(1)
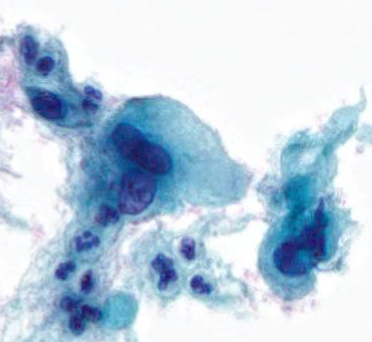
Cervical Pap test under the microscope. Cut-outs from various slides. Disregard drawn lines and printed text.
Read as squamous cell carcinoma (SCC).
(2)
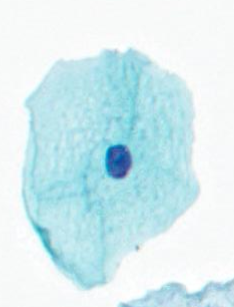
Interpretation: intermediate squamous cell(s).
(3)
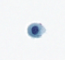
The finding here is parabasal cell(s).
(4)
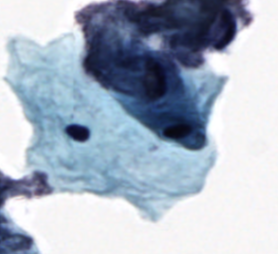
Seen here: superficial squamous cell(s) (category: normal cellular component).
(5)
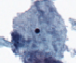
Gardnerella vaginalis. Category: organism.
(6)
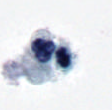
This shows polymorphonuclear neutrophil(s).
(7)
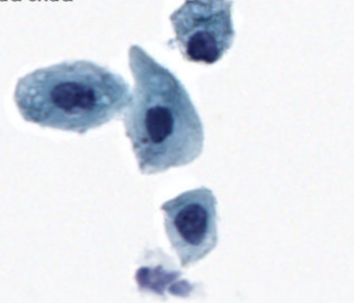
The finding here is ASC-US.
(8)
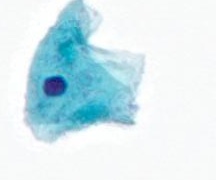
Intermediate squamous cell(s).